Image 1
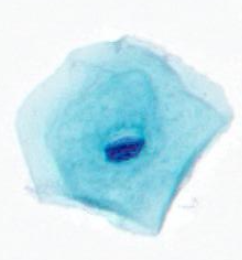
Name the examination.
Papanicolaou-stained cervical cytology.
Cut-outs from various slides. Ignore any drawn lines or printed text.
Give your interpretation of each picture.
Superficial squamous cell(s).
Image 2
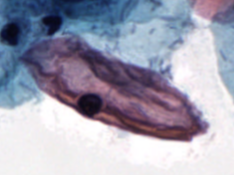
Interpretation: superficial squamous cell(s).
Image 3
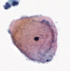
Superficial squamous cell(s). Category: normal cellular component.
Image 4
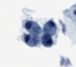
The finding here is endocervical cell(s).
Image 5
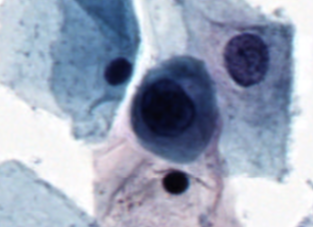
The finding here is LSIL.
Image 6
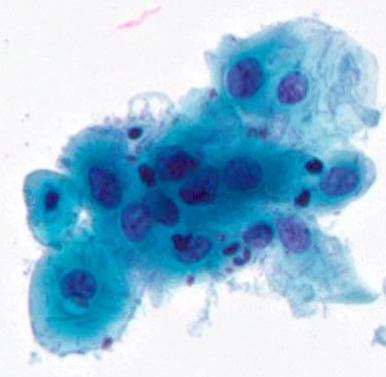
The finding here is parabasal cell(s).